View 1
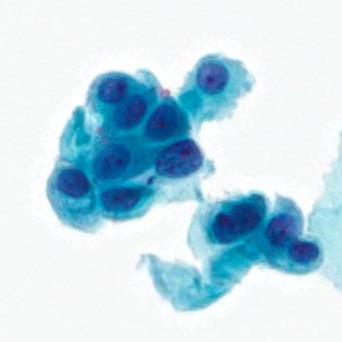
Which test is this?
Gynecologic cytology (Pap test).
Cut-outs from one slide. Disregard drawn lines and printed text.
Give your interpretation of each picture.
Seen here: squamous metaplasia (category: non-neoplastic finding).
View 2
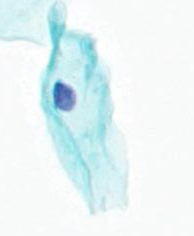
Intermediate squamous cell(s). Category: normal cellular component.
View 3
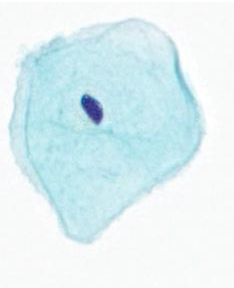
Read as superficial squamous cell(s).
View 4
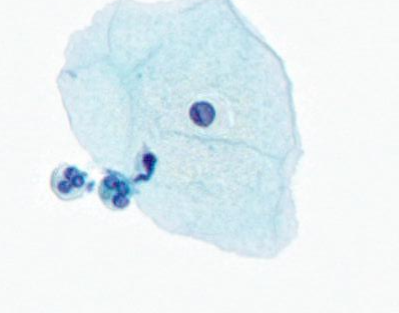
Read as intermediate squamous cell(s).
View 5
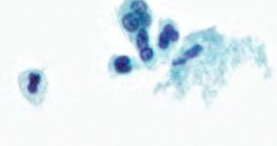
This shows neutrophil(s).
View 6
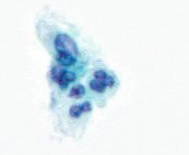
Interpretation: neutrophil(s).
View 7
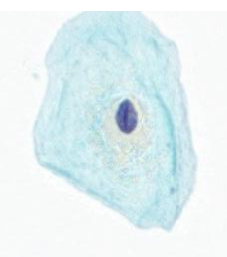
Seen here: intermediate squamous cell(s) (category: normal cellular component).
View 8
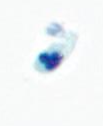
Neutrophil(s).